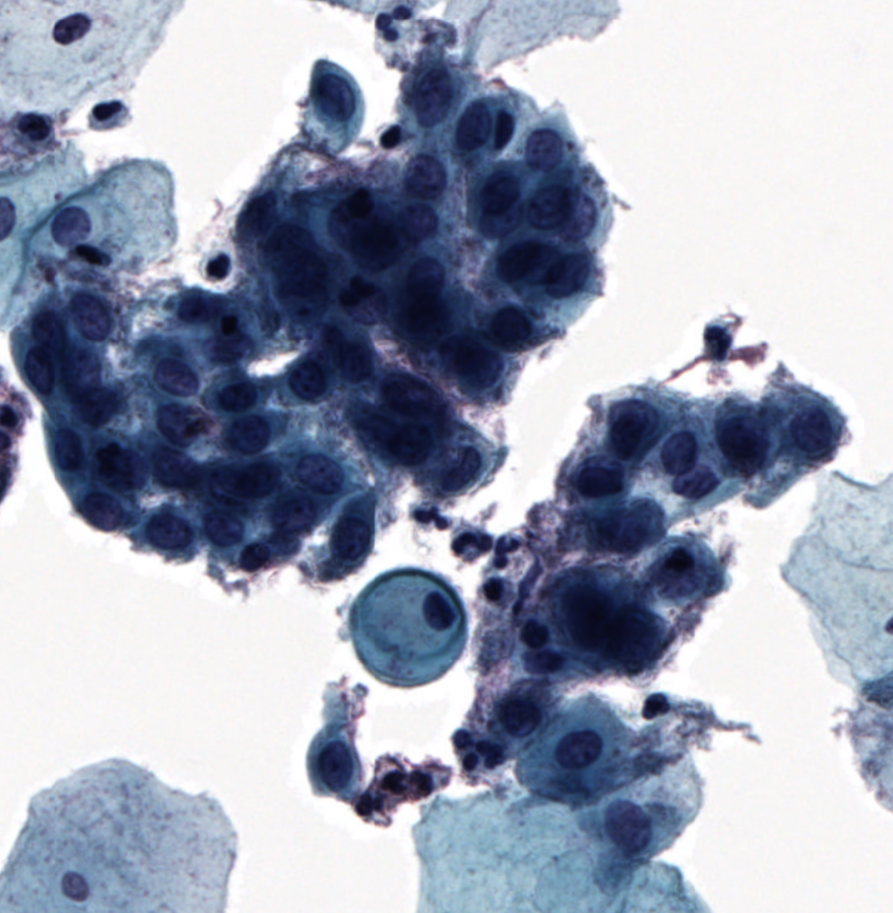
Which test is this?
Cervical cytology, Papanicolaou stain.
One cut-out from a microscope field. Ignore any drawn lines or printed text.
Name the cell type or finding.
Seen here: squamous metaplasia (category: non-neoplastic finding).